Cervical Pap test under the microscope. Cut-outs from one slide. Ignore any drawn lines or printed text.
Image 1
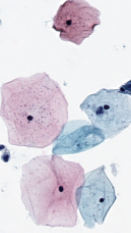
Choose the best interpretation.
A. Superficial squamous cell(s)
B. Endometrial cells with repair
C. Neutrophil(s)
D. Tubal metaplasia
A. Superficial squamous cell(s)
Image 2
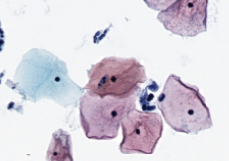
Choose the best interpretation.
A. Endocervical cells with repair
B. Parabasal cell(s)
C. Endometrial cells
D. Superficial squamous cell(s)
D. Superficial squamous cell(s)